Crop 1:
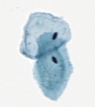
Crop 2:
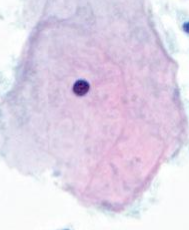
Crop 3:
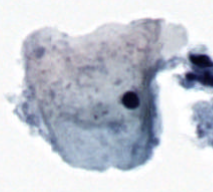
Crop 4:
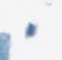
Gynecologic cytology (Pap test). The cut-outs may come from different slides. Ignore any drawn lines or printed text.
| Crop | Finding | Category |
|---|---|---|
| 1 | superficial squamous cell(s) | normal cellular component |
| 2 | superficial squamous cell(s) | normal cellular component |
| 3 | superficial squamous cell(s) | normal cellular component |
| 4 | Trichomonas vaginalis | organism |